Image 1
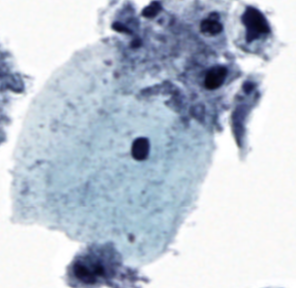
Papanicolaou-stained cervical cytology.
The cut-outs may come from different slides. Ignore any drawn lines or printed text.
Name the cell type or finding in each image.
The finding here is intermediate squamous cell(s).
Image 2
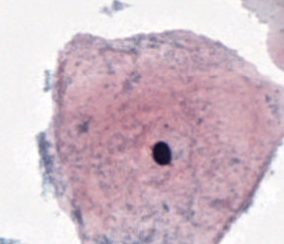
Read as superficial squamous cell(s).
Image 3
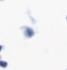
The finding here is Trichomonas vaginalis.
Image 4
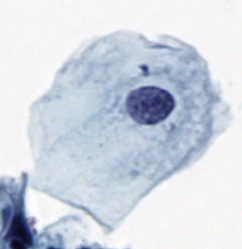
Interpretation: intermediate squamous cell(s).